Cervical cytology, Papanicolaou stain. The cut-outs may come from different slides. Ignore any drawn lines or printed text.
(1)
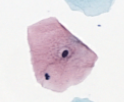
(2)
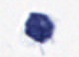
Image 1: superficial squamous cell(s)
Image 2: lymphocyte(s)